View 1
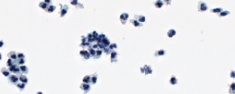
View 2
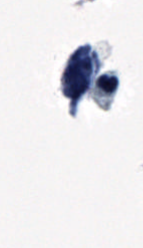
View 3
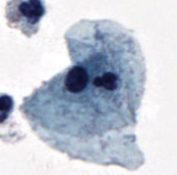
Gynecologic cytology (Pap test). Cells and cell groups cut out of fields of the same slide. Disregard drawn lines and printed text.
View 1: polymorphonuclear neutrophil(s)
View 2: polymorphonuclear neutrophil(s)
View 3: intermediate squamous cell(s)